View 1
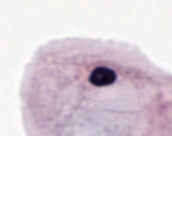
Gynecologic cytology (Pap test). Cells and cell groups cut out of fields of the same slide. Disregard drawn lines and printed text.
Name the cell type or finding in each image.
Read as superficial squamous cell(s).
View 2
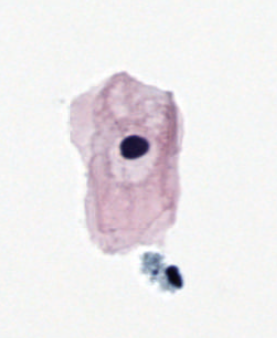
Read as superficial squamous cell(s).
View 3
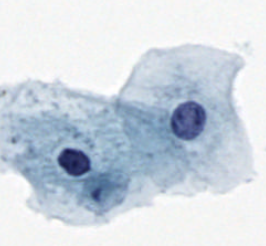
Seen here: intermediate squamous cell(s) (category: normal cellular component).
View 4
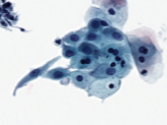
Seen here: squamous metaplasia (category: non-neoplastic finding).
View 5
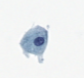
This shows squamous metaplasia.
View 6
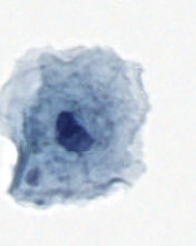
This shows intermediate squamous cell(s).
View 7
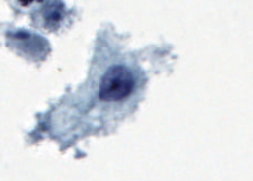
Intermediate squamous cell(s).
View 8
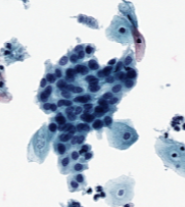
Read as squamous cell(s) with repair.